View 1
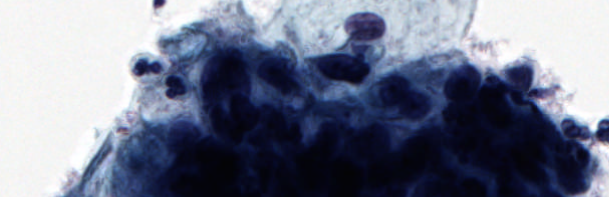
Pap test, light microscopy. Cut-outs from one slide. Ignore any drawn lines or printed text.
Seen here: high-grade squamous intraepithelial lesion (HSIL) (category: epithelial cell abnormality, squamous).
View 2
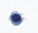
This shows high-grade squamous intraepithelial lesion (HSIL).
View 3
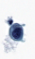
Read as high-grade squamous intraepithelial lesion (HSIL).
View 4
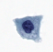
Low-grade squamous intraepithelial lesion (LSIL).
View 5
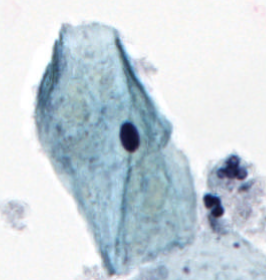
Seen here: superficial squamous cell(s) (category: normal cellular component).
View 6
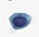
Read as high-grade squamous intraepithelial lesion (HSIL).
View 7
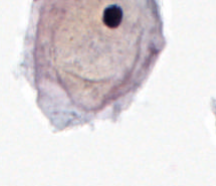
This shows superficial squamous cell(s).
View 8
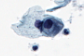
Low-grade squamous intraepithelial lesion (LSIL). Category: epithelial cell abnormality, squamous.